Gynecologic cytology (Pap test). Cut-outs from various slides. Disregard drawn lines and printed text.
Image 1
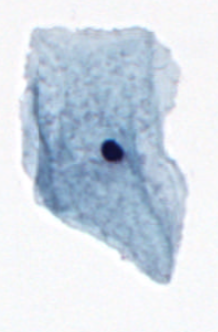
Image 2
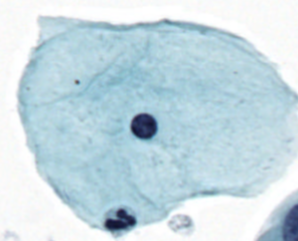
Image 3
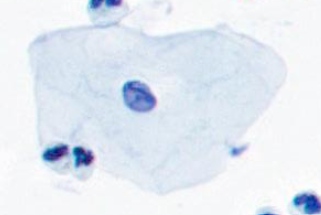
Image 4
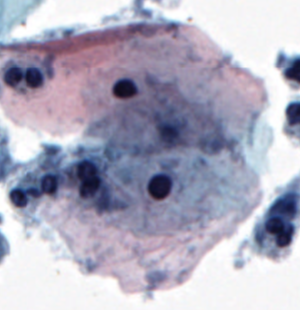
Image 1: superficial squamous cell(s)
Image 2: superficial squamous cell(s)
Image 3: intermediate squamous cell(s)
Image 4: superficial squamous cell(s)